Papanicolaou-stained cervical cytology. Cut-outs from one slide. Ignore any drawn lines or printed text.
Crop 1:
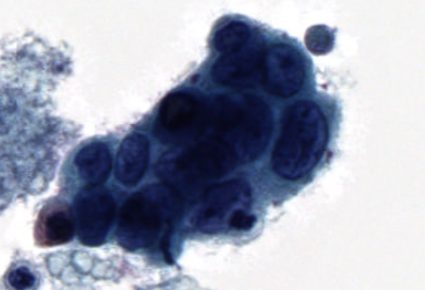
{"finding": "ASC-H", "category": "epithelial cell abnormality, squamous"}
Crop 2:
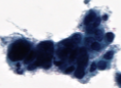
{"finding": "ASC-H", "category": "epithelial cell abnormality, squamous"}
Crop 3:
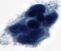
{"finding": "ASC-H", "category": "epithelial cell abnormality, squamous"}